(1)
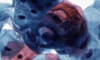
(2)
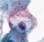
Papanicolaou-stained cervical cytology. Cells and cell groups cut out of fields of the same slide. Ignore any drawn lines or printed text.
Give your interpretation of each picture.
Image 1: LSIL
Image 2: LSIL